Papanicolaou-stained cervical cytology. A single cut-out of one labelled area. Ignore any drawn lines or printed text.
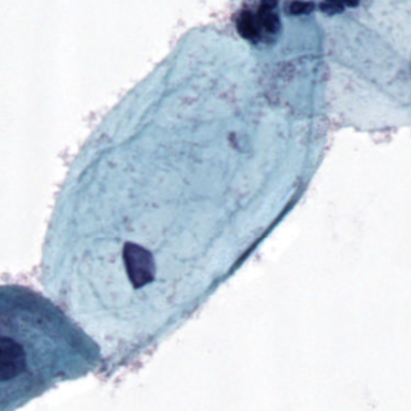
Seen here: intermediate squamous cell(s) (category: normal cellular component).